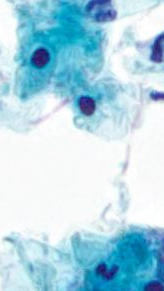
Cervical cytology, Papanicolaou stain.
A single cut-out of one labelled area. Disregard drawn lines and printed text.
Candida spp.